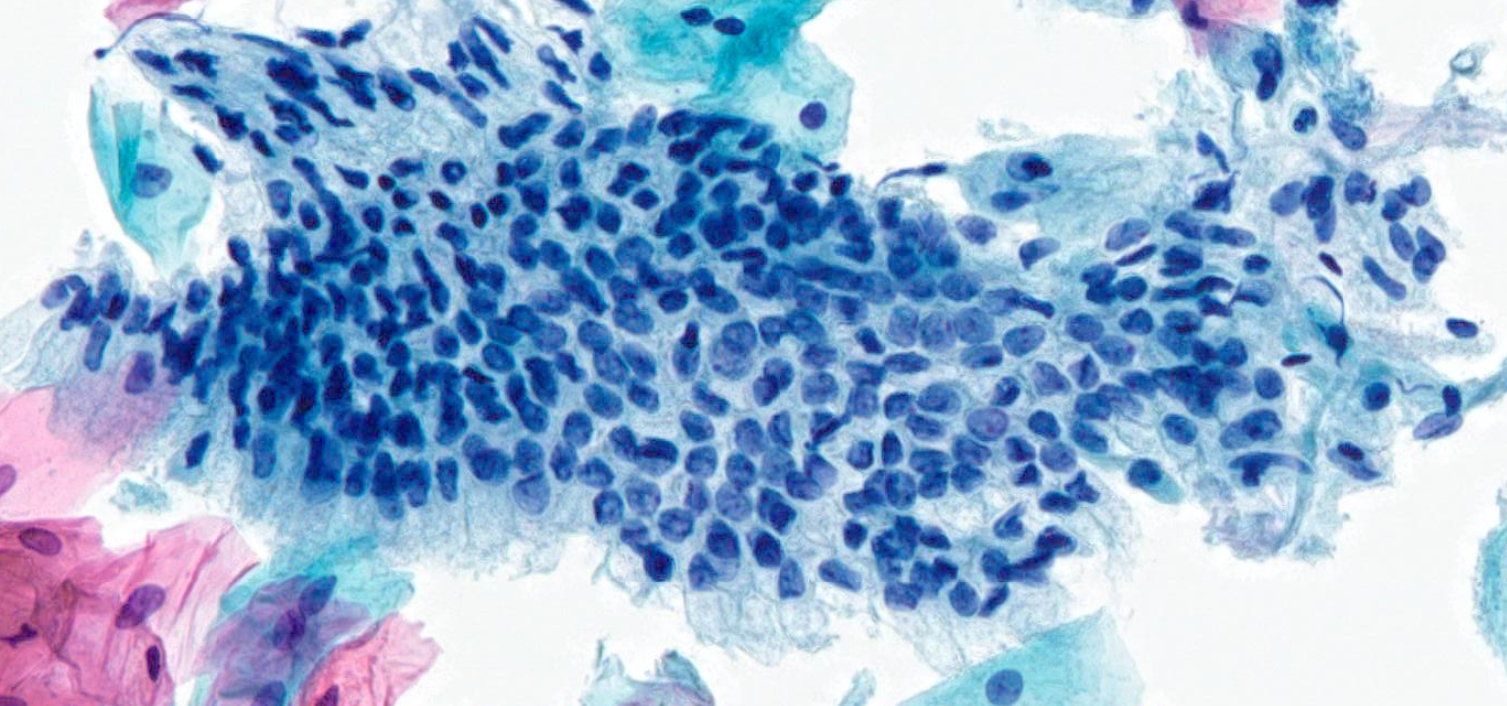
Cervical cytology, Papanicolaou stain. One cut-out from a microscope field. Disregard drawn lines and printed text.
Interpretation: endocervical glandular cell(s).